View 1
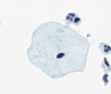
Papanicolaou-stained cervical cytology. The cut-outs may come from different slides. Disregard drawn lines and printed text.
Finding: superficial squamous cell(s)
Category: normal cellular component
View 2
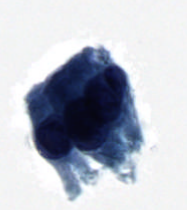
Finding: endocervical cell(s)
Category: normal cellular component
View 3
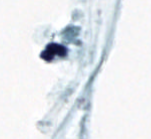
Finding: polymorphonuclear neutrophil(s)
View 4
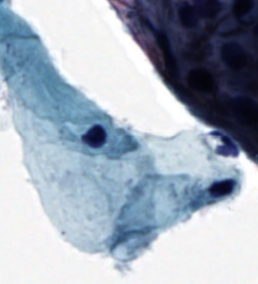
Finding: superficial squamous cell(s)
Category: normal cellular component